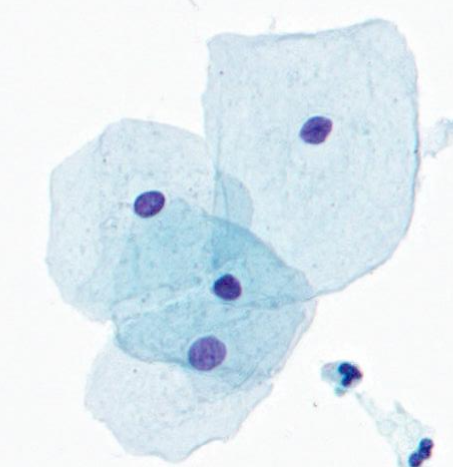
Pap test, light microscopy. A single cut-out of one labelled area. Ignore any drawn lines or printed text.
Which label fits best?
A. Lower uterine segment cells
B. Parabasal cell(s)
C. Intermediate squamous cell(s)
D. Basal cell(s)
C. Intermediate squamous cell(s)